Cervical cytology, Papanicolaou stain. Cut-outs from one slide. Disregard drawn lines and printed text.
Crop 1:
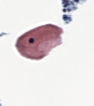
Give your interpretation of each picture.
Read as superficial squamous cell(s).
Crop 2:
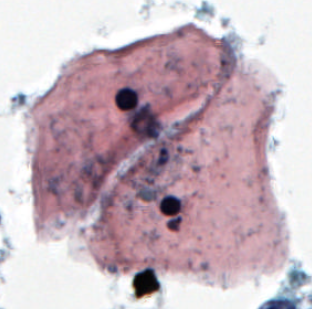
Seen here: superficial squamous cell(s) (category: normal cellular component).
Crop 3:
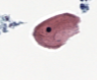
This shows superficial squamous cell(s).
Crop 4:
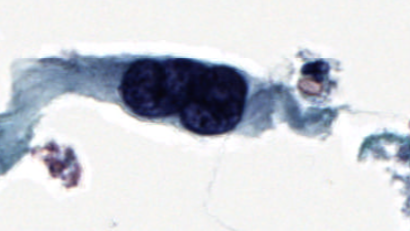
The finding here is HSIL.
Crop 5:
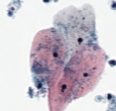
The finding here is superficial squamous cell(s).
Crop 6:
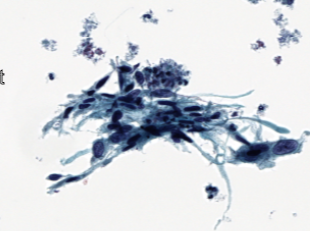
Squamous cell carcinoma (SCC).